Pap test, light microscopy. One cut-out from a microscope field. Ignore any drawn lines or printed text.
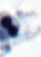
Read as neutrophil(s).